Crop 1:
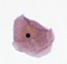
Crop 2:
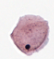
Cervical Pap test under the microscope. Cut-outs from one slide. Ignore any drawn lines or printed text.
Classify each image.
Crop 1: superficial squamous cell(s)
Crop 2: superficial squamous cell(s)